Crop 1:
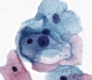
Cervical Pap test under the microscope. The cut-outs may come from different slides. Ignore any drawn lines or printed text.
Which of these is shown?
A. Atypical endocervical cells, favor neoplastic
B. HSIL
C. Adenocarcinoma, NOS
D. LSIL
D. LSIL
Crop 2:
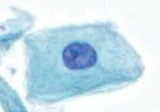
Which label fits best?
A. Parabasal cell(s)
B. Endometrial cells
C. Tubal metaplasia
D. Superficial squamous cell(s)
A. Parabasal cell(s)
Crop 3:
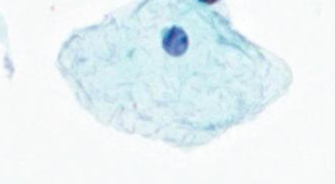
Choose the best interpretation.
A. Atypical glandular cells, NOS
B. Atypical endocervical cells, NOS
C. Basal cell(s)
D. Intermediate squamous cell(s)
D. Intermediate squamous cell(s)